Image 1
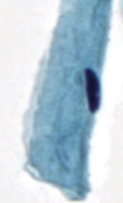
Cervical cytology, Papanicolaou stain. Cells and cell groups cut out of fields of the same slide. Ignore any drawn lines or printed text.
Seen here: superficial squamous cell(s) (category: normal cellular component).
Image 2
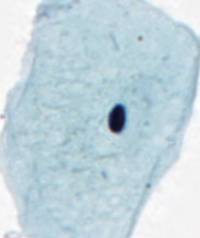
This shows superficial squamous cell(s).
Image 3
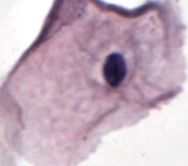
Superficial squamous cell(s).
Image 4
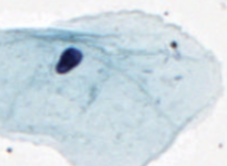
Superficial squamous cell(s). Category: normal cellular component.
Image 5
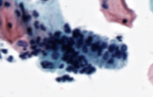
Read as endocervical cell(s).
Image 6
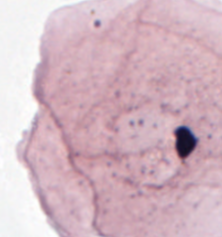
Superficial squamous cell(s).